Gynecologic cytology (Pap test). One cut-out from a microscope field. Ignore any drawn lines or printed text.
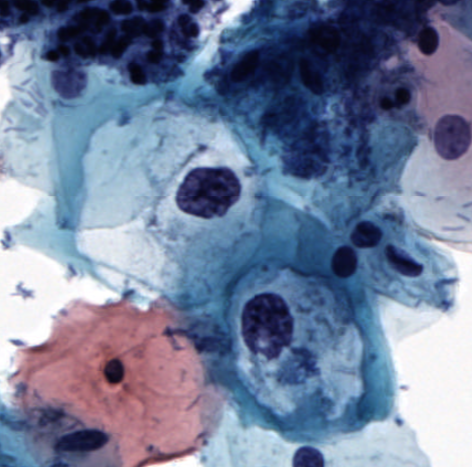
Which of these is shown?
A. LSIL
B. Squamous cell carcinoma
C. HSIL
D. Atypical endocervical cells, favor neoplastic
A. LSIL